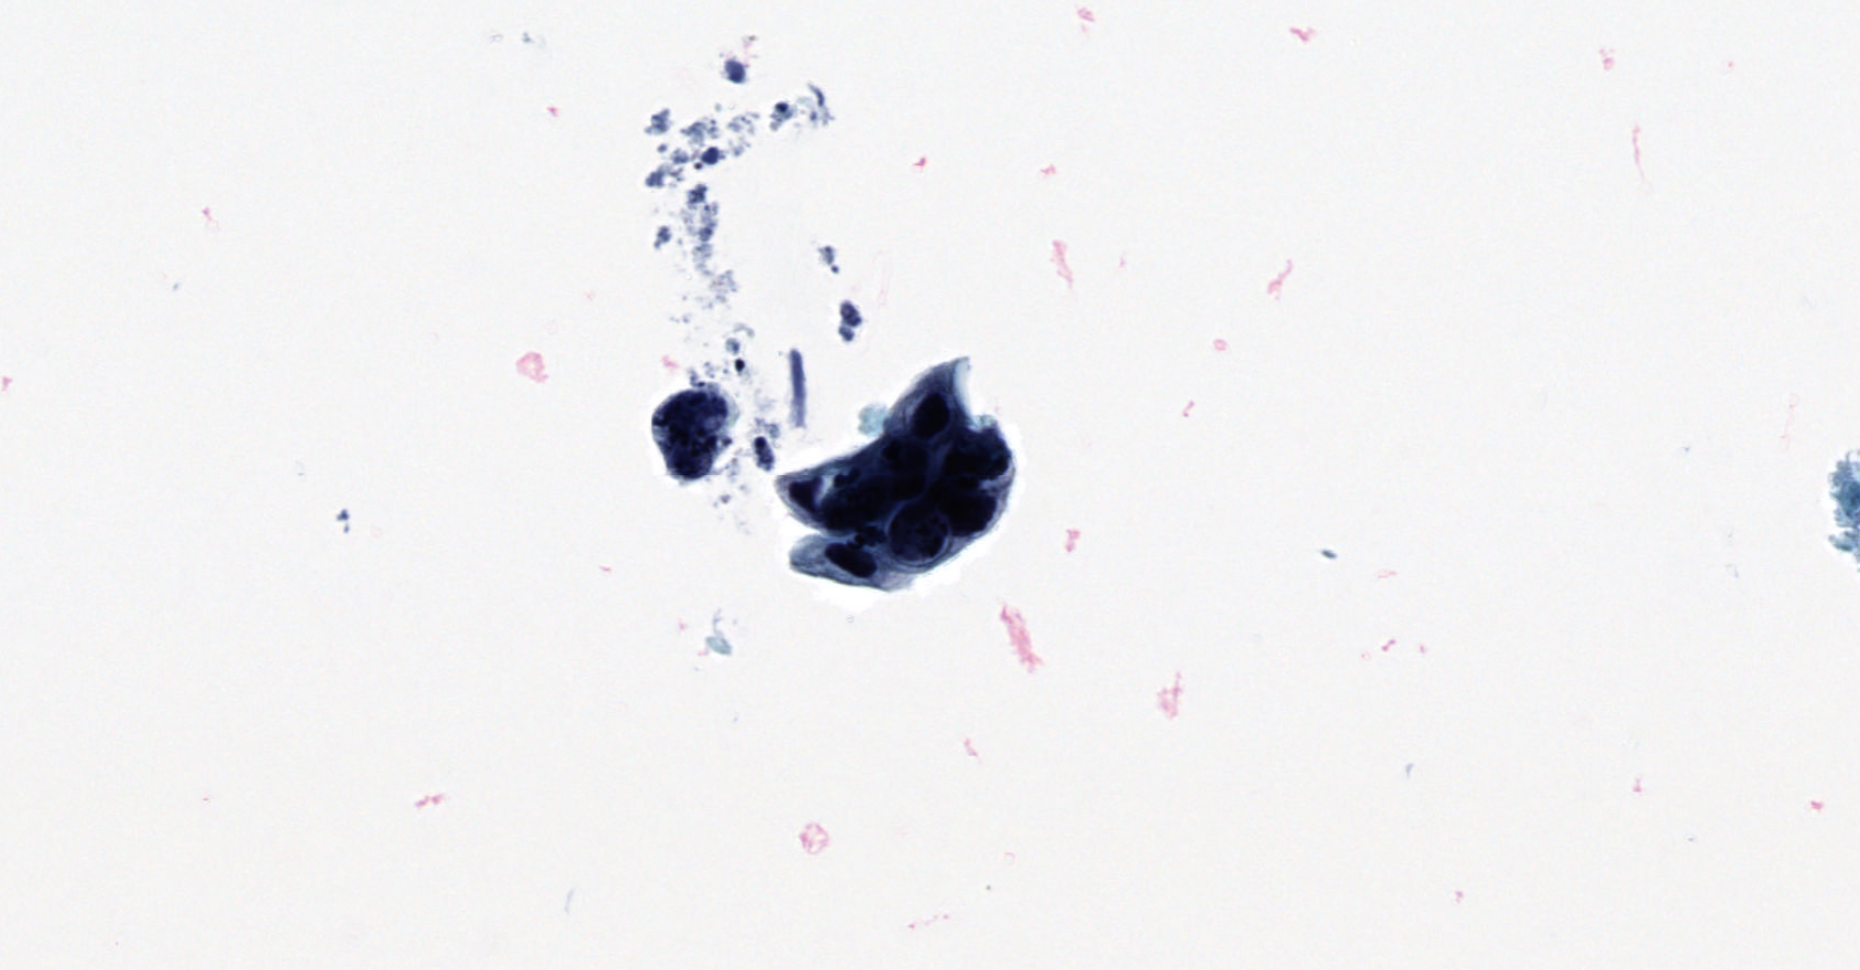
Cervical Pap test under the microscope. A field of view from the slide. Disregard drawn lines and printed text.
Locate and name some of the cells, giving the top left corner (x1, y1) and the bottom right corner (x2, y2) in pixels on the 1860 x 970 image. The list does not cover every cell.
- x1=542, y1=224, x2=1163, y2=681: high-grade squamous intraepithelial lesion (HSIL)